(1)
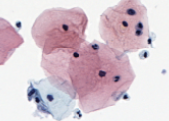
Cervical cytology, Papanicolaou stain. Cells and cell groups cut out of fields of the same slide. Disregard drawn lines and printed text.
Finding: superficial squamous cell(s)
Category: normal cellular component
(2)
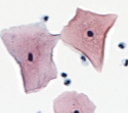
Finding: superficial squamous cell(s)
Category: normal cellular component
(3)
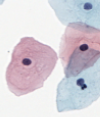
Finding: superficial squamous cell(s)
Category: normal cellular component
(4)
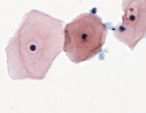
Finding: superficial squamous cell(s)
Category: normal cellular component
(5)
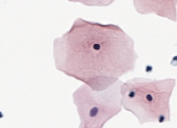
Finding: superficial squamous cell(s)
Category: normal cellular component